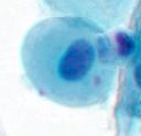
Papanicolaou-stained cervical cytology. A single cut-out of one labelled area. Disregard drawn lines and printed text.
{"finding": "intermediate squamous cell(s)", "category": "normal cellular component"}